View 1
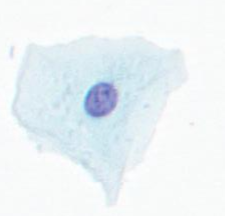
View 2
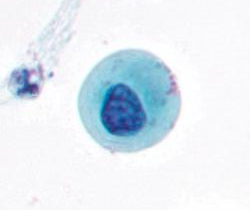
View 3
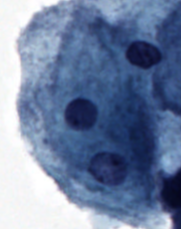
Cervical Pap test under the microscope.
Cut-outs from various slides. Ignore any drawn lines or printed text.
{"view_1": "intermediate squamous cell(s)", "view_2": "HSV-infected cell(s)", "view_3": "intermediate squamous cell(s)"}